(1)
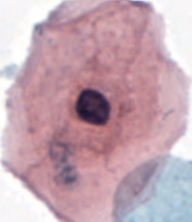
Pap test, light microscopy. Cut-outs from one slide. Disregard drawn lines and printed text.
Finding: superficial squamous cell(s)
Category: normal cellular component
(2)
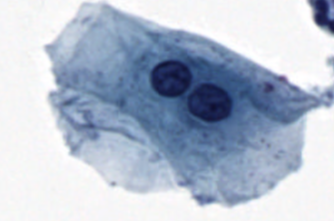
Finding: ASC-US
Category: epithelial cell abnormality, squamous
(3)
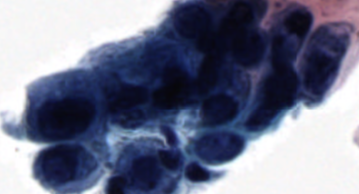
Finding: endocervical glandular cell(s)
Category: normal cellular component